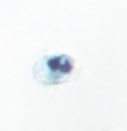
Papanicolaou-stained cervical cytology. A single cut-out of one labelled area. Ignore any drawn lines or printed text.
Finding: neutrophil(s)